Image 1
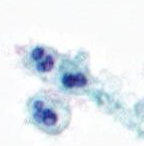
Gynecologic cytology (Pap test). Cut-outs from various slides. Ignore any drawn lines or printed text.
Read as neutrophil(s).
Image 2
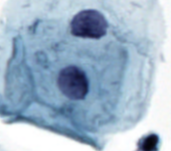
This shows intermediate squamous cell(s).
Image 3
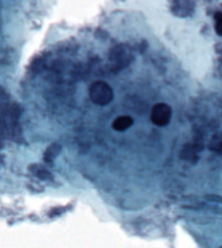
The finding here is Gardnerella vaginalis (shift in flora suggestive of bacterial vaginosis).